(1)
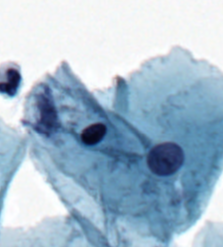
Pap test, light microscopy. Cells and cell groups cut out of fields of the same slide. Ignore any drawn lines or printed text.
{"finding": "intermediate squamous cell(s)", "category": "normal cellular component"}
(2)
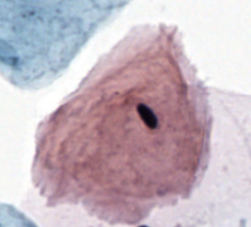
{"finding": "superficial squamous cell(s)", "category": "normal cellular component"}
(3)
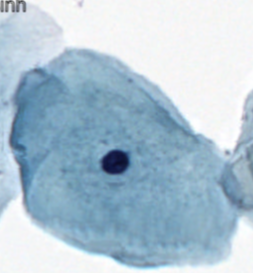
{"finding": "intermediate squamous cell(s)", "category": "normal cellular component"}
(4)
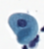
{"finding": "squamous metaplasia", "category": "non-neoplastic finding"}
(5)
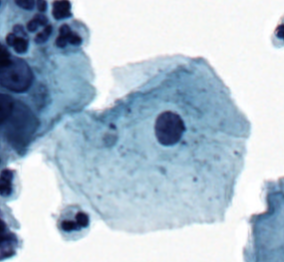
{"finding": "intermediate squamous cell(s)", "category": "normal cellular component"}
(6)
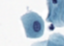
{"finding": "squamous metaplasia", "category": "non-neoplastic finding"}